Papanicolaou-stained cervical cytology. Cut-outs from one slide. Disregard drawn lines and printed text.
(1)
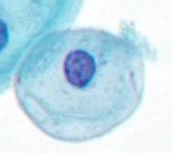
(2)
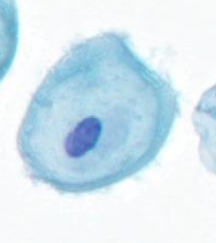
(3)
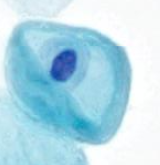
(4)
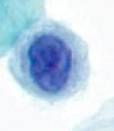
Image 1: intermediate squamous cell(s)
Image 2: intermediate squamous cell(s)
Image 3: intermediate squamous cell(s)
Image 4: ASC-H